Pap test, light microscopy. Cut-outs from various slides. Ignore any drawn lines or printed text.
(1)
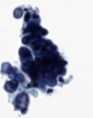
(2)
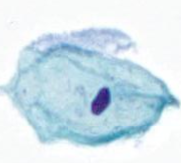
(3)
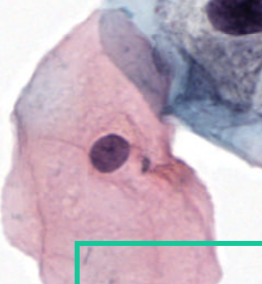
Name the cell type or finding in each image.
Image 1: endometrial cells
Image 2: superficial squamous cell(s)
Image 3: intermediate squamous cell(s)